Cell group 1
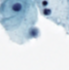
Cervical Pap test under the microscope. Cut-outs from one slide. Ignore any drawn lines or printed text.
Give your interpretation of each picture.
This shows Trichomonas vaginalis.
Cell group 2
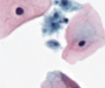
Seen here: Trichomonas vaginalis (category: organism).
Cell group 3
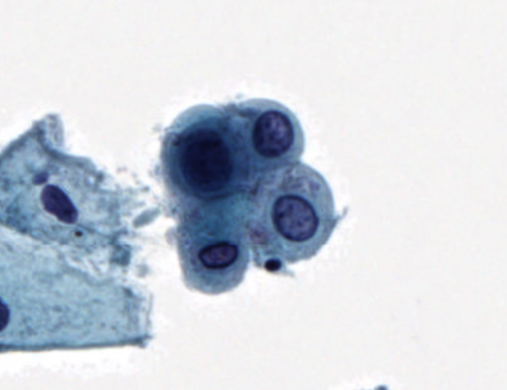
Parabasal cell(s). Category: normal cellular component.
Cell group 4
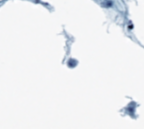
Trichomonas vaginalis.